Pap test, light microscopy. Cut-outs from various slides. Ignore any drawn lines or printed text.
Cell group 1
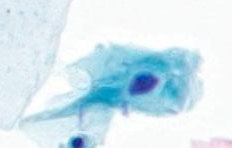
Squamous metaplasia.
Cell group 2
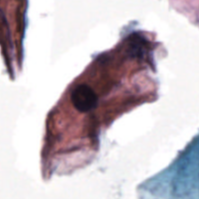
Interpretation: superficial squamous cell(s).
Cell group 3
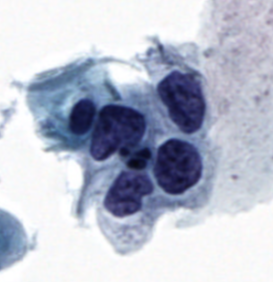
Interpretation: high-grade squamous intraepithelial lesion (HSIL).